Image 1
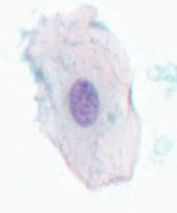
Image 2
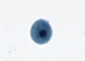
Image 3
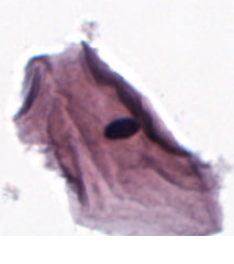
Gynecologic cytology (Pap test).
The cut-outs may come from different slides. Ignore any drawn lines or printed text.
Image 1: keratotic change
Image 2: parabasal cell(s)
Image 3: superficial squamous cell(s)